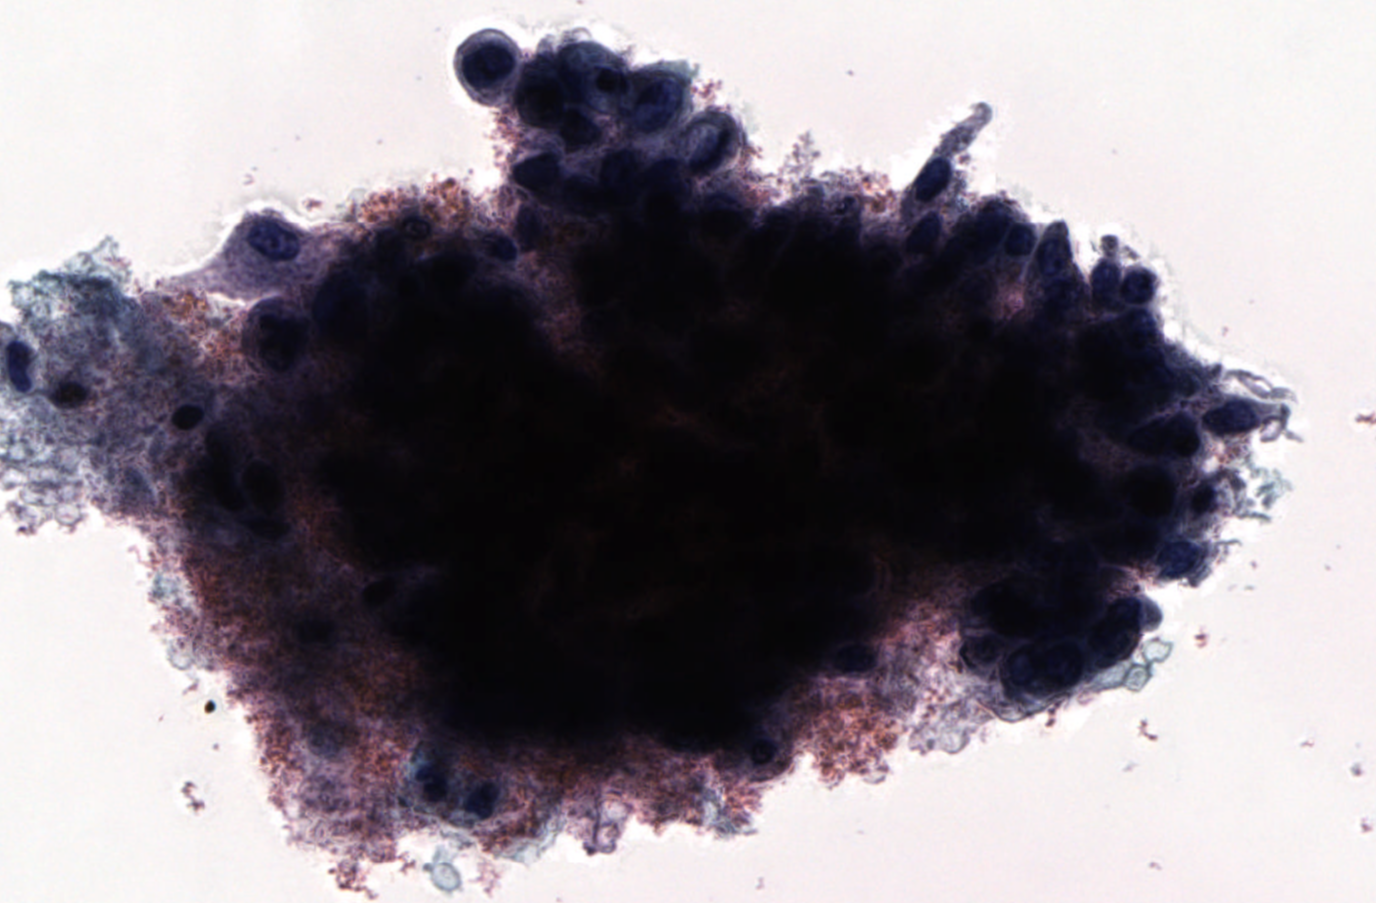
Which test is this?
Cervical cytology, Papanicolaou stain.
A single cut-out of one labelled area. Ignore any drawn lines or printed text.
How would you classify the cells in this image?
Seen here: squamous cell carcinoma (SCC) (category: epithelial cell abnormality, squamous).